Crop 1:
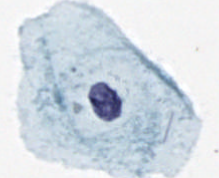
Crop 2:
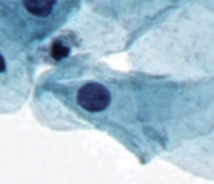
Pap test, light microscopy.
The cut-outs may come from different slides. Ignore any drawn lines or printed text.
Crop 1: intermediate squamous cell(s)
Crop 2: intermediate squamous cell(s)